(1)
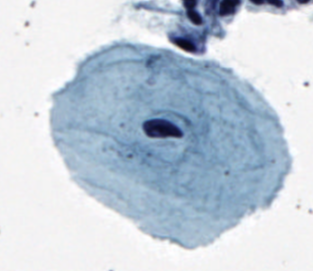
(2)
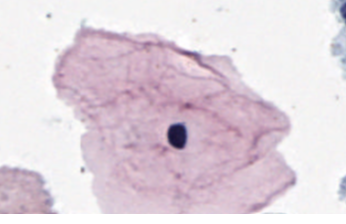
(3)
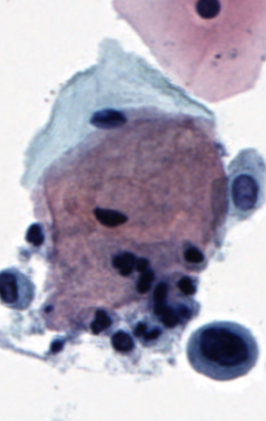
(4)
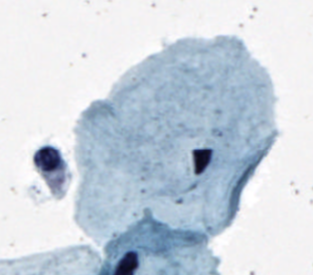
Pap test, light microscopy.
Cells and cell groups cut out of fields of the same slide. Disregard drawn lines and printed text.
Image 1: superficial squamous cell(s)
Image 2: superficial squamous cell(s)
Image 3: superficial squamous cell(s)
Image 4: superficial squamous cell(s)